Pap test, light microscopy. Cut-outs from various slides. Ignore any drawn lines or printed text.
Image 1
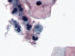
Finding: Trichomonas vaginalis
Category: organism
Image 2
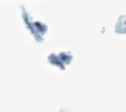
Finding: Trichomonas vaginalis
Category: organism
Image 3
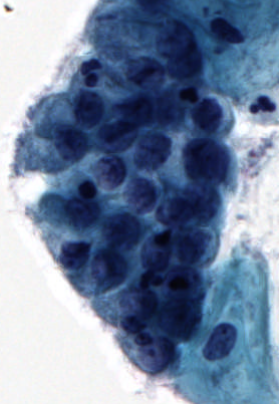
Finding: endocervical glandular cell(s)
Category: normal cellular component
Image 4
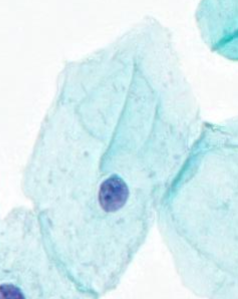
Finding: intermediate squamous cell(s)
Category: normal cellular component
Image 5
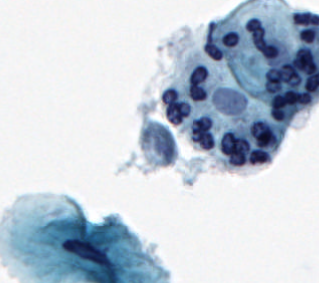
Finding: Trichomonas vaginalis
Category: organism
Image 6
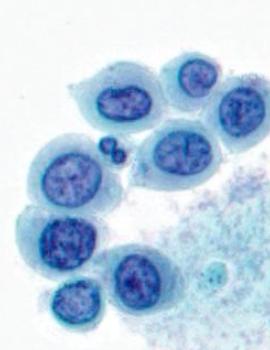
Finding: high-grade squamous intraepithelial lesion (HSIL)
Category: epithelial cell abnormality, squamous
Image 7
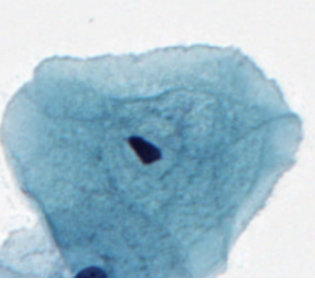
Finding: superficial squamous cell(s)
Category: normal cellular component
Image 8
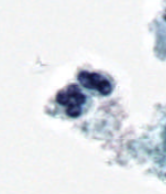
Finding: neutrophil(s)